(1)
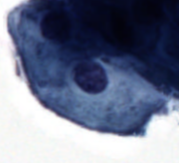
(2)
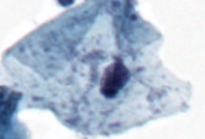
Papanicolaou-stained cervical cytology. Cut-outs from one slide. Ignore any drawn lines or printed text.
Image 1: intermediate squamous cell(s)
Image 2: intermediate squamous cell(s)